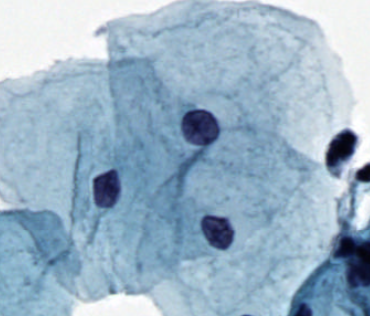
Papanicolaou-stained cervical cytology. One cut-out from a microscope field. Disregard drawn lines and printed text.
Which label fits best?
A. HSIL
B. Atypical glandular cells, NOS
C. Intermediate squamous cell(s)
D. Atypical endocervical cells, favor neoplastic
C. Intermediate squamous cell(s)